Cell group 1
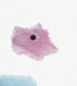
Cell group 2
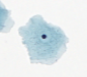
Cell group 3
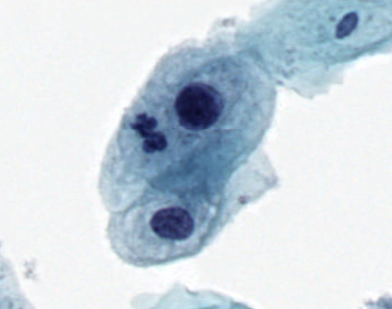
Pap test, light microscopy.
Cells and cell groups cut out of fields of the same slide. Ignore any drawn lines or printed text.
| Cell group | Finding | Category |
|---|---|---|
| 1 | superficial squamous cell(s) | normal cellular component |
| 2 | superficial squamous cell(s) | normal cellular component |
| 3 | intermediate squamous cell(s) | normal cellular component |